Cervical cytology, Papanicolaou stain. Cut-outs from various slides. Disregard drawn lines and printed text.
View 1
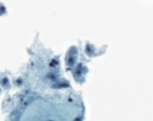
Read as Trichomonas vaginalis.
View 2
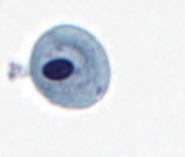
Parabasal cell(s). Category: normal cellular component.
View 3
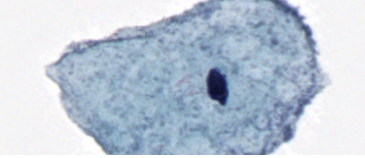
Read as intermediate squamous cell(s).
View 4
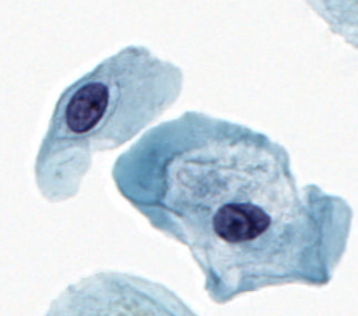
Read as atypical squamous cells of undetermined significance (ASC-US).
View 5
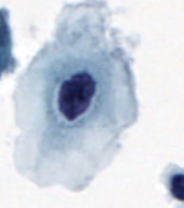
Intermediate squamous cell(s).